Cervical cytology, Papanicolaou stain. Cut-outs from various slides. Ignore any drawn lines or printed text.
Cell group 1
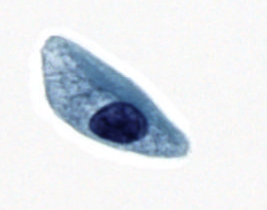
Finding: atypical squamous cells of undetermined significance (ASC-US)
Category: epithelial cell abnormality, squamous
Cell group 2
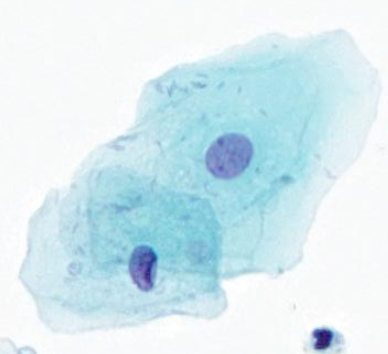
Finding: intermediate squamous cell(s)
Category: normal cellular component
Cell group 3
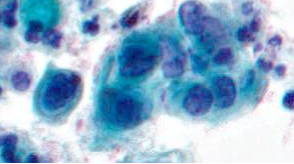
Finding: squamous cell carcinoma (SCC)
Category: epithelial cell abnormality, squamous
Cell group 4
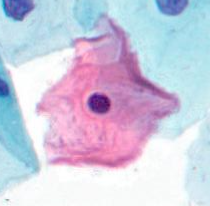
Finding: superficial squamous cell(s)
Category: normal cellular component